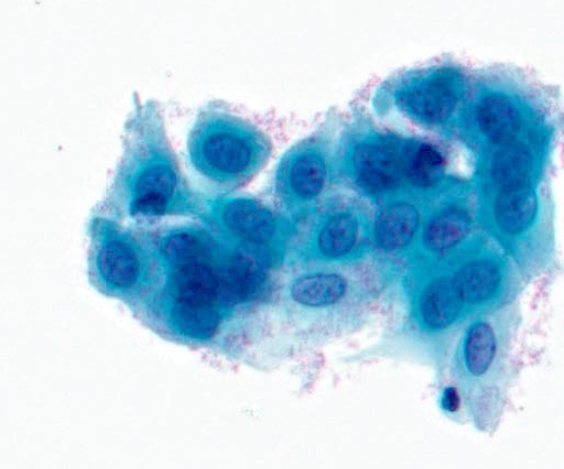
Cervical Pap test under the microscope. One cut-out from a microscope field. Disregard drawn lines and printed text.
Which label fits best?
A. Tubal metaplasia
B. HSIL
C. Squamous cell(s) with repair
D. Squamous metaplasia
D. Squamous metaplasia